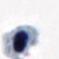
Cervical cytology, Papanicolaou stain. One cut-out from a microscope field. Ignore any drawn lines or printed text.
Finding: polymorphonuclear neutrophil(s)